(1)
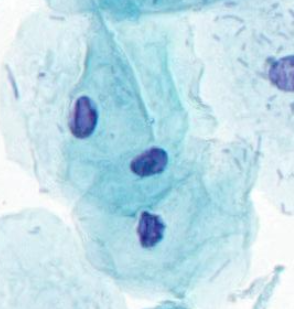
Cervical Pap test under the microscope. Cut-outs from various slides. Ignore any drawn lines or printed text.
Read as superficial squamous cell(s).
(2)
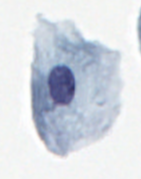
The finding here is intermediate squamous cell(s).